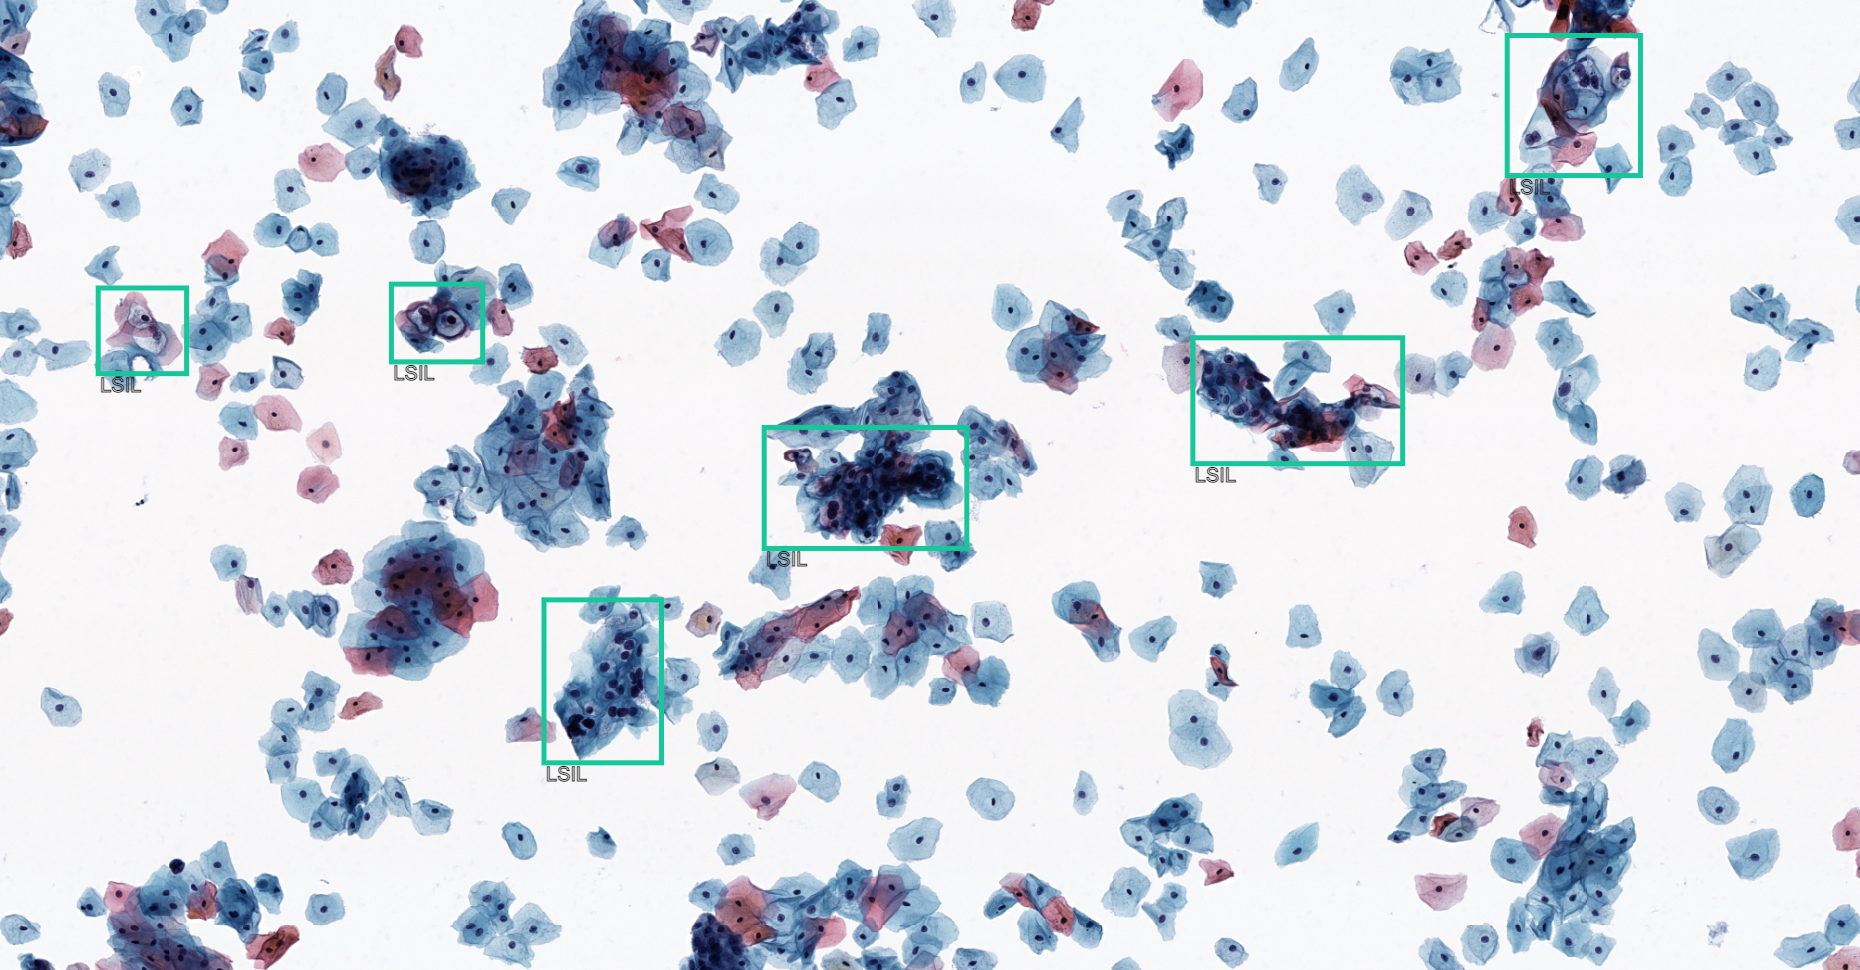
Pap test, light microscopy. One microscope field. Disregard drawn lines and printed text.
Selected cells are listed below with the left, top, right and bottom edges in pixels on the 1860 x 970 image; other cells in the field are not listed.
Low-grade squamous intraepithelial lesion (LSIL) at left=98, top=288, right=187, bottom=374
Superficial squamous cell(s) at left=275, top=409, right=374, bottom=515
Low-grade squamous intraepithelial lesion (LSIL) at left=391, top=284, right=483, bottom=362
Low-grade squamous intraepithelial lesion (LSIL) at left=544, top=600, right=661, bottom=763
Low-grade squamous intraepithelial lesion (LSIL) at left=736, top=1, right=844, bottom=65
Low-grade squamous intraepithelial lesion (LSIL) at left=764, top=427, right=967, bottom=548
Intermediate squamous cell(s) at left=975, top=35, right=1069, bottom=122
Low-grade squamous intraepithelial lesion (LSIL) at left=1193, top=338, right=1403, bottom=464
Superficial squamous cell(s) at left=1477, top=495, right=1570, bottom=577
Low-grade squamous intraepithelial lesion (LSIL) at left=1507, top=35, right=1640, bottom=176
Low-grade squamous intraepithelial lesion (LSIL) at left=1542, top=348, right=1606, bottom=426